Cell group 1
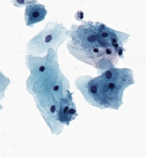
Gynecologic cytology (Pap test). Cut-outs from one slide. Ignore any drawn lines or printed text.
Read as intermediate squamous cell(s).
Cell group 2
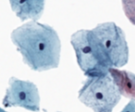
Seen here: intermediate squamous cell(s) (category: normal cellular component).
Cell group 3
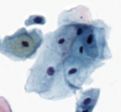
Seen here: intermediate squamous cell(s) (category: normal cellular component).